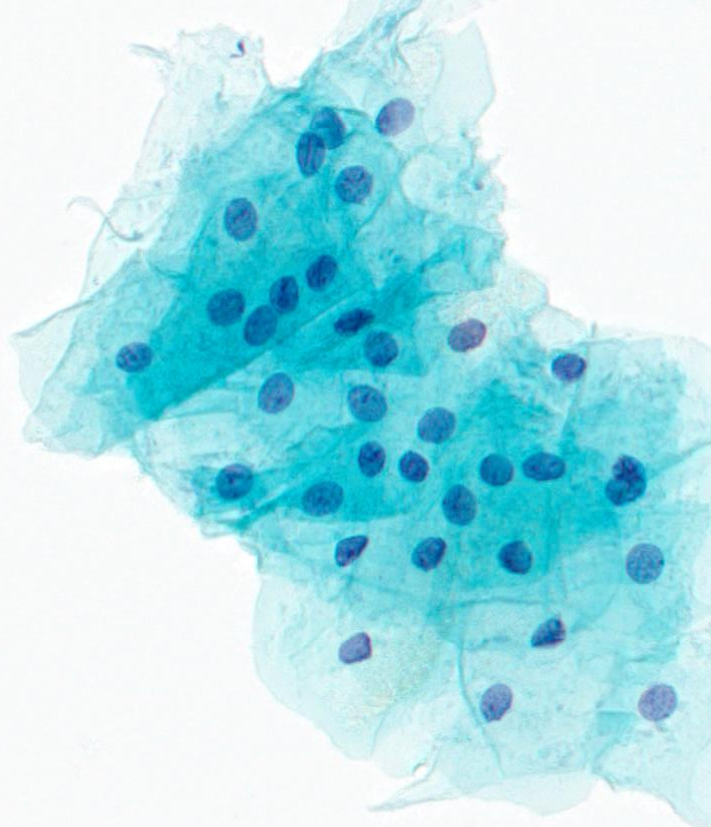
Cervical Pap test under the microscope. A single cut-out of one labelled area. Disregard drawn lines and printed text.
Intermediate squamous cell(s).